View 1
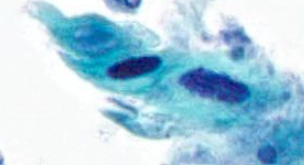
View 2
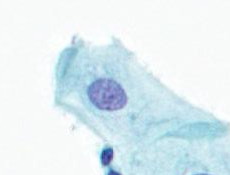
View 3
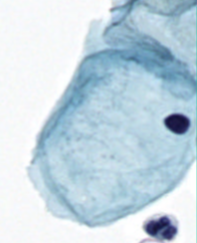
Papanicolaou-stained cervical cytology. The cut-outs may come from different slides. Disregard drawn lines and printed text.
View 1: LSIL
View 2: intermediate squamous cell(s)
View 3: superficial squamous cell(s)